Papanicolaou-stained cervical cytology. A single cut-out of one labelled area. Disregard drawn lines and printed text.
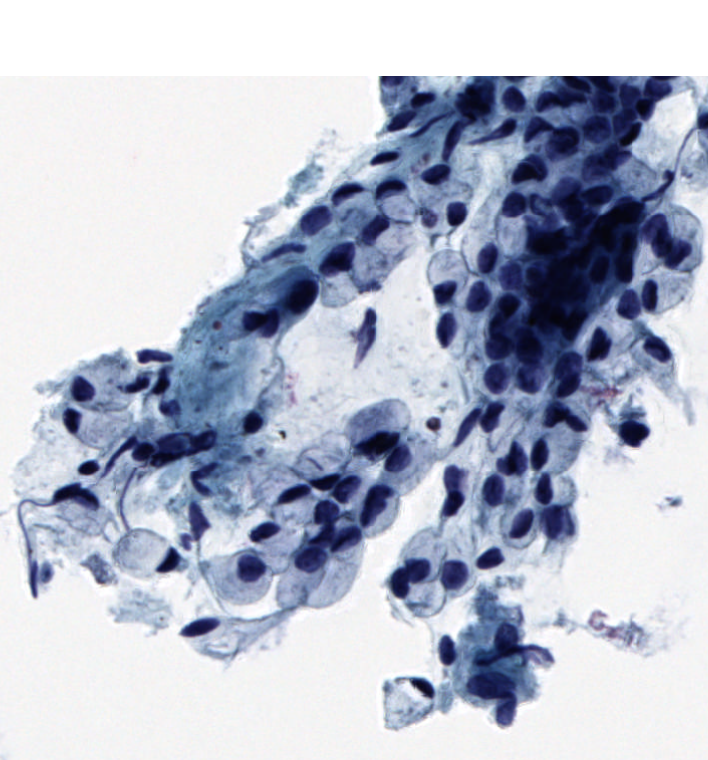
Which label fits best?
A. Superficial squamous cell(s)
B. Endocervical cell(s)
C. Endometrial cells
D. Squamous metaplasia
B. Endocervical cell(s)